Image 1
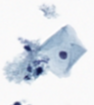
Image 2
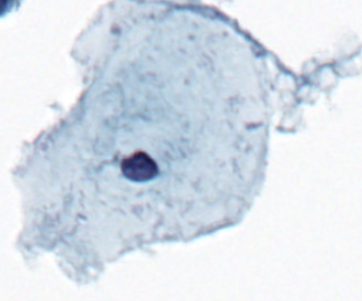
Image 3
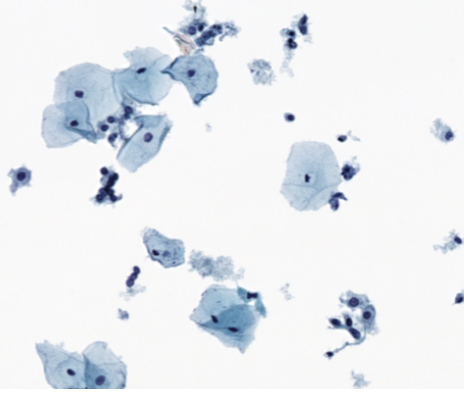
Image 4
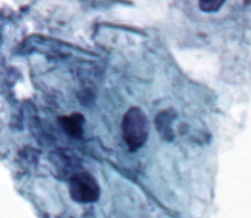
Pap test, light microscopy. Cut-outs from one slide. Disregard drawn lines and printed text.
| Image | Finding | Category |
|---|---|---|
| 1 | superficial squamous cell(s) | normal cellular component |
| 2 | intermediate squamous cell(s) | normal cellular component |
| 3 | superficial squamous cell(s) | normal cellular component |
| 4 | intermediate squamous cell(s) | normal cellular component |